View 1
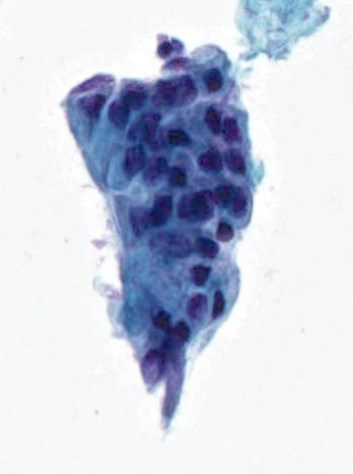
Cervical Pap test under the microscope.
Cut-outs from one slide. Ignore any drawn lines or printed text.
Finding: endocervical glandular cell(s)
Category: normal cellular component
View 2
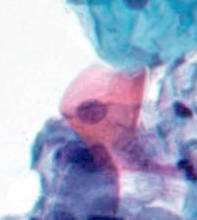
Finding: squamous cell(s) with repair
Category: non-neoplastic finding
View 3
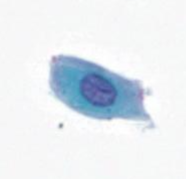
Finding: squamous metaplasia
Category: non-neoplastic finding